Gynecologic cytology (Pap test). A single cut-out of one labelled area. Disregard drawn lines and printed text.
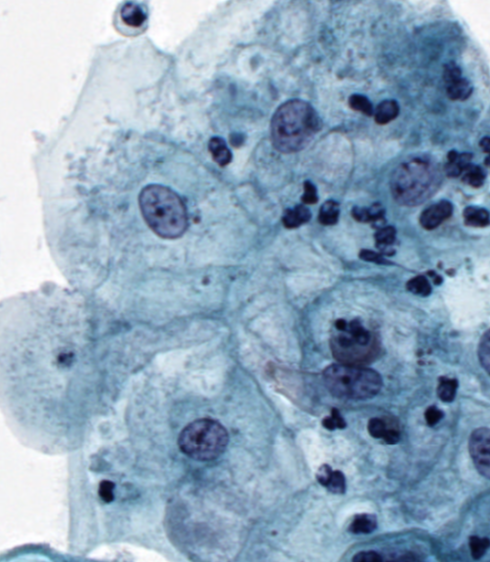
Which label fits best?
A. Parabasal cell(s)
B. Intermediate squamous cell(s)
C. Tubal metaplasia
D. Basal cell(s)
B. Intermediate squamous cell(s)